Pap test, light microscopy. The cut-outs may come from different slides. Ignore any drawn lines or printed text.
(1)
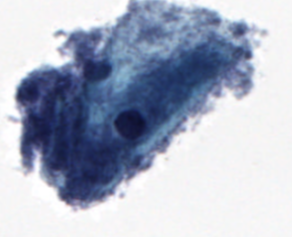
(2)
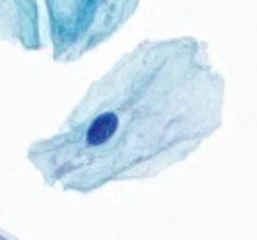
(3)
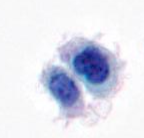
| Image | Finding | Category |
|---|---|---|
| 1 | shift in flora suggestive of bacterial vaginosis | organism |
| 2 | intermediate squamous cell(s) | normal cellular component |
| 3 | HSIL | epithelial cell abnormality, squamous |